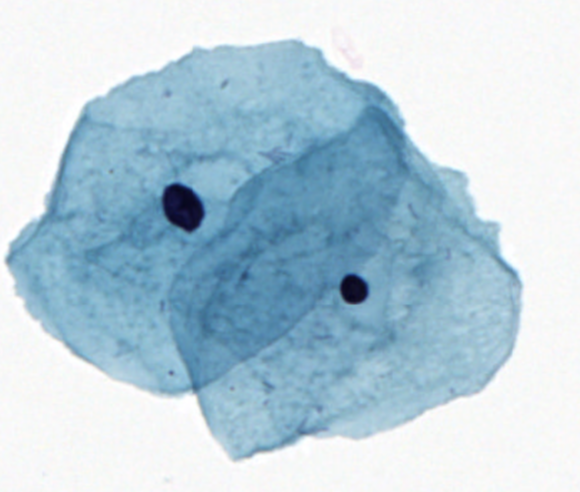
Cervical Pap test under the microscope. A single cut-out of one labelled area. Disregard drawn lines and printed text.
{"finding": "superficial squamous cell(s)", "category": "normal cellular component"}